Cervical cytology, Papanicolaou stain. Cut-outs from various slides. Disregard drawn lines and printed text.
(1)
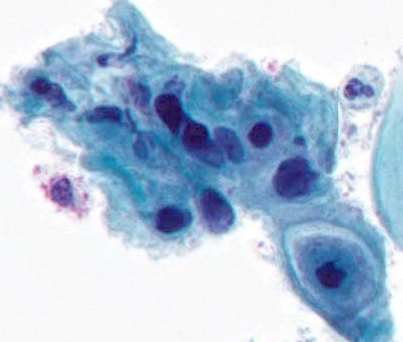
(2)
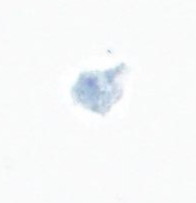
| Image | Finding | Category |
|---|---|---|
| 1 | LSIL | epithelial cell abnormality, squamous |
| 2 | Trichomonas vaginalis | organism |